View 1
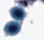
Cervical Pap test under the microscope.
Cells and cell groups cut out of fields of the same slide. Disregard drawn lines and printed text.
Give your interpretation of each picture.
Basal cell(s). Category: normal cellular component.
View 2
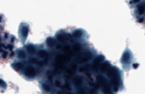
Squamous metaplasia. Category: non-neoplastic finding.
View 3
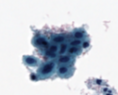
Parabasal cell(s).
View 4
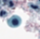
The finding here is basal cell(s).
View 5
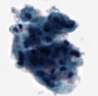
Read as parabasal cell(s).
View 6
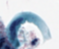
Seen here: squamous metaplasia (category: non-neoplastic finding).